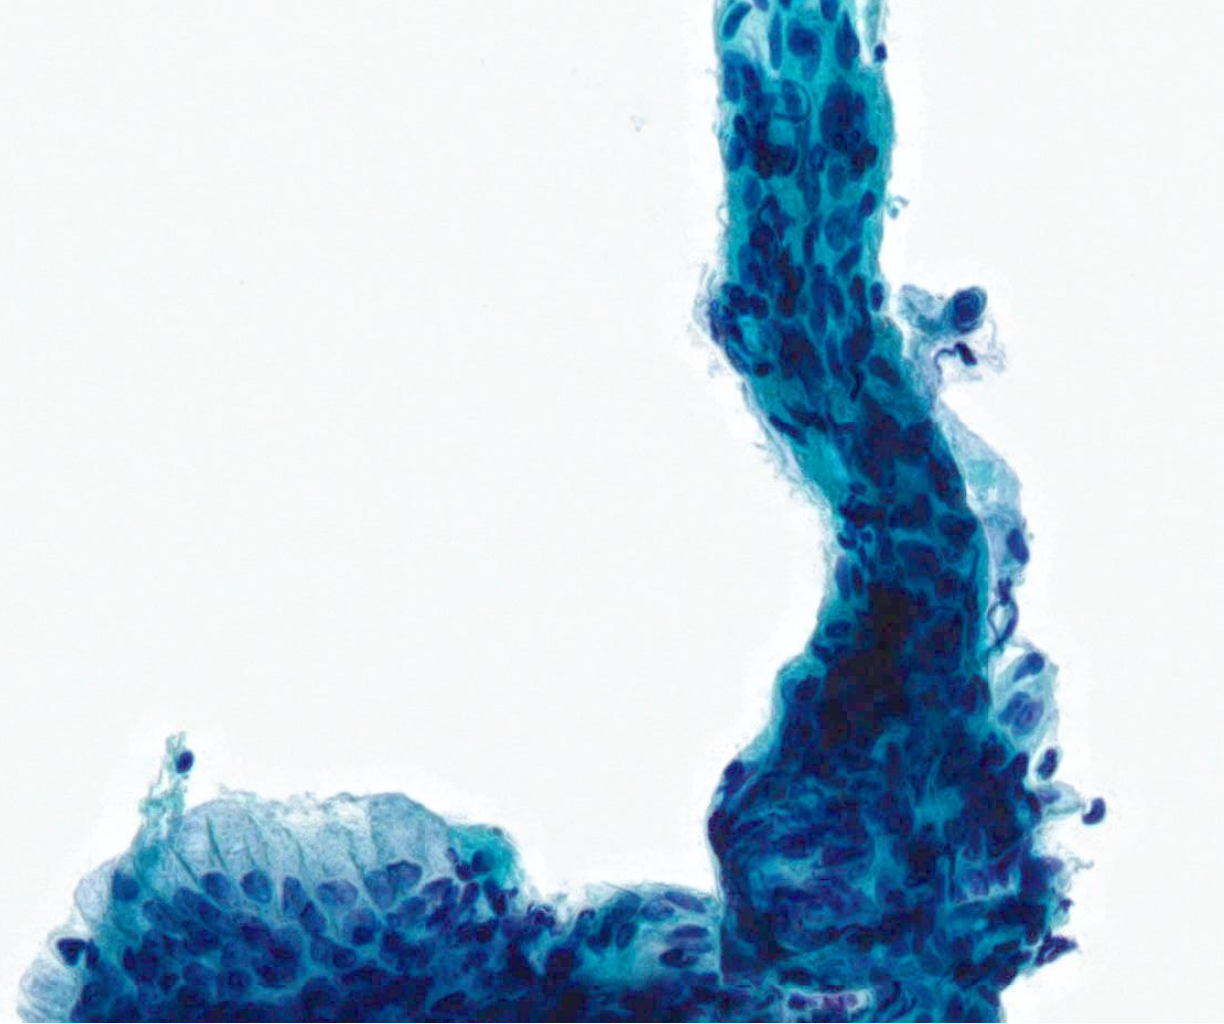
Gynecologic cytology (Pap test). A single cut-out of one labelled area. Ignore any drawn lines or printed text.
Endocervical glandular cell(s).